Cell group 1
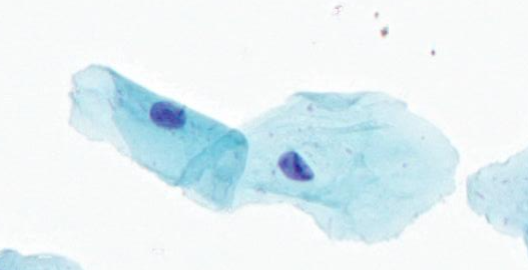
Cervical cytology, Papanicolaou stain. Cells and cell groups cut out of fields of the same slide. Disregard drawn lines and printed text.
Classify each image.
Read as intermediate squamous cell(s).
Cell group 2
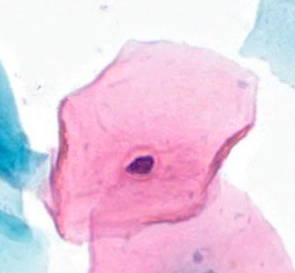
This shows superficial squamous cell(s).
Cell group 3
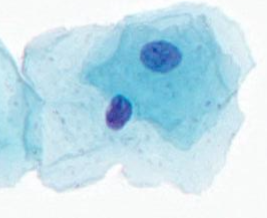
This shows intermediate squamous cell(s).
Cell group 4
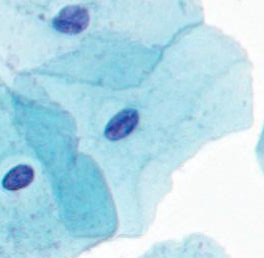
Intermediate squamous cell(s).
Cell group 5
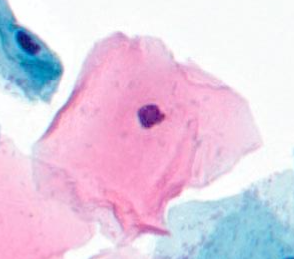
The finding here is superficial squamous cell(s).
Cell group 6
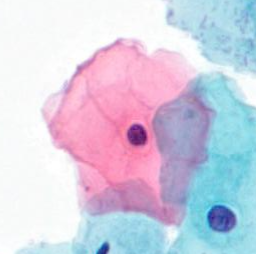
Seen here: superficial squamous cell(s) (category: normal cellular component).